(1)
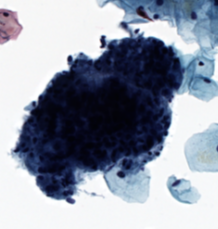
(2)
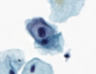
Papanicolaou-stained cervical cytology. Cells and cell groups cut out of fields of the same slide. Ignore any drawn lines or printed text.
Image 1: endocervical glandular cell(s)
Image 2: LSIL